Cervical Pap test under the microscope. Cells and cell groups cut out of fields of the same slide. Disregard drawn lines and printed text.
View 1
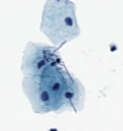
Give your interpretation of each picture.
Fungal organisms morphologically consistent with Candida spp. Category: organism.
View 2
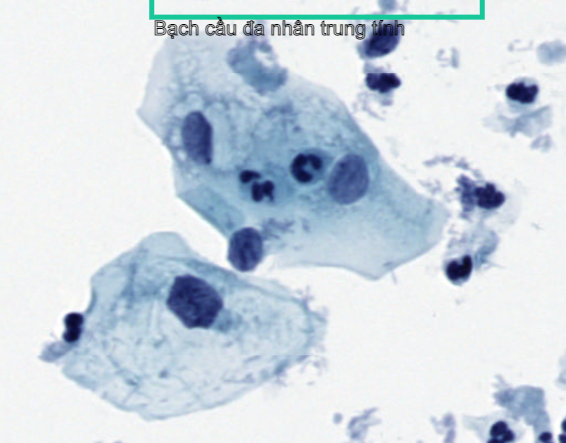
Seen here: atypical squamous cells of undetermined significance (ASC-US) (category: epithelial cell abnormality, squamous).